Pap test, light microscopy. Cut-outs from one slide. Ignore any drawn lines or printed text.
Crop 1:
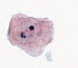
Finding: superficial squamous cell(s)
Category: normal cellular component
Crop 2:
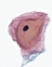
Finding: superficial squamous cell(s)
Category: normal cellular component
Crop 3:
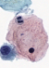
Finding: superficial squamous cell(s)
Category: normal cellular component